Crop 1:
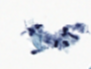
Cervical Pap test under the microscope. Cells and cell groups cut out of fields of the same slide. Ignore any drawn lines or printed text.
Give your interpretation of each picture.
Read as polymorphonuclear neutrophil(s).
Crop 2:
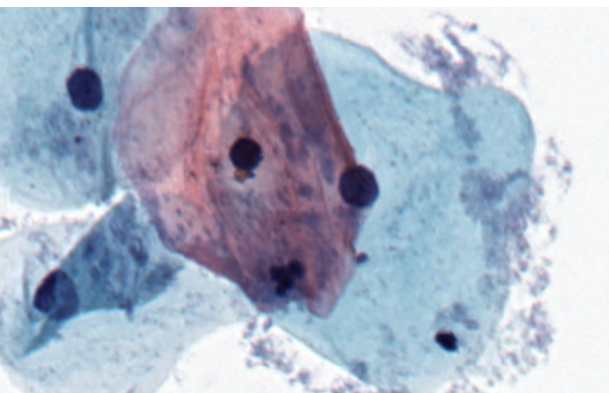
The finding here is superficial squamous cell(s).